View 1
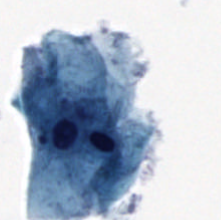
Gynecologic cytology (Pap test).
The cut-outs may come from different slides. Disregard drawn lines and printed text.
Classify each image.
This shows intermediate squamous cell(s).
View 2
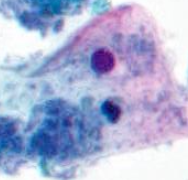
This shows Gardnerella vaginalis (shift in flora suggestive of bacterial vaginosis).
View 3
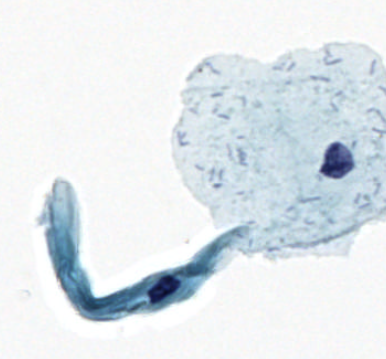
Interpretation: intermediate squamous cell(s).
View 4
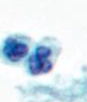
Neutrophil(s).
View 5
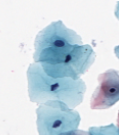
Intermediate squamous cell(s). Category: normal cellular component.